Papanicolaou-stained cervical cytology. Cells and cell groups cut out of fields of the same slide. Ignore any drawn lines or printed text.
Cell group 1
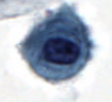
This shows parabasal cell(s).
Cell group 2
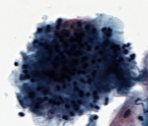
Polymorphonuclear neutrophil(s).